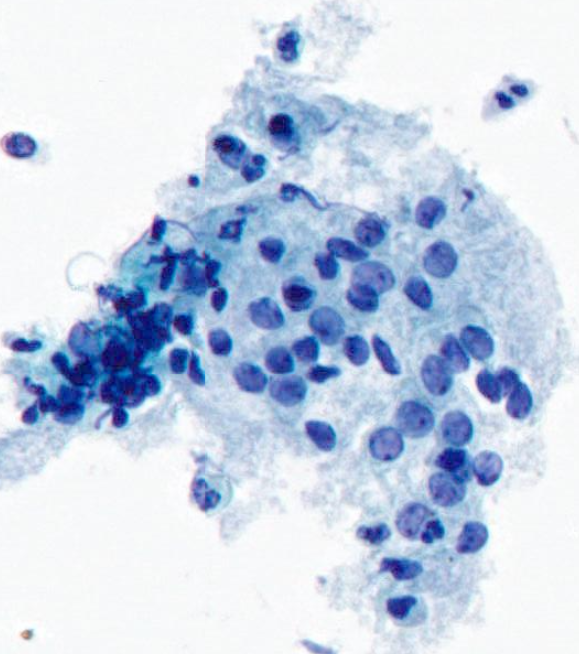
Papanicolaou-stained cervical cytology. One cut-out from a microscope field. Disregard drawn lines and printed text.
Interpretation: endocervical cell(s).